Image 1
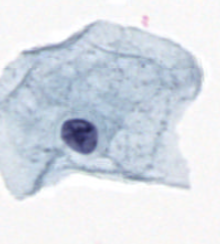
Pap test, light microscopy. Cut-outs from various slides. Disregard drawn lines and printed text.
Intermediate squamous cell(s).
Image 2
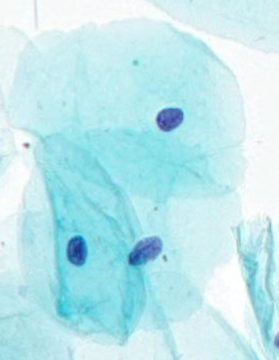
Read as intermediate squamous cell(s).
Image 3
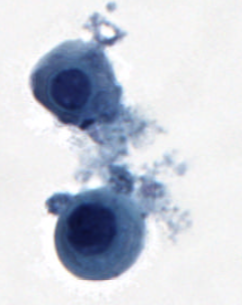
ASC-H. Category: epithelial cell abnormality, squamous.
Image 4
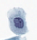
The finding here is parabasal cell(s).
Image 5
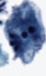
Gardnerella vaginalis (shift in flora suggestive of bacterial vaginosis).
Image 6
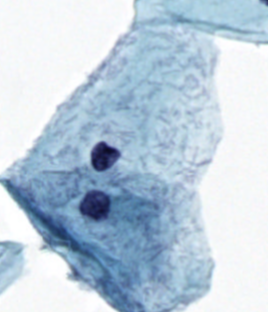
Intermediate squamous cell(s). Category: normal cellular component.
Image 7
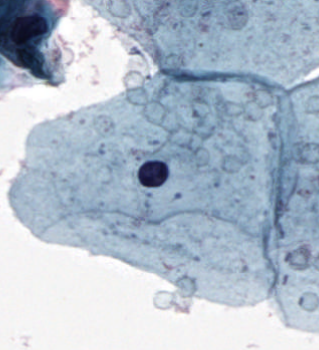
This shows intermediate squamous cell(s).
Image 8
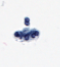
The finding here is neutrophil(s).